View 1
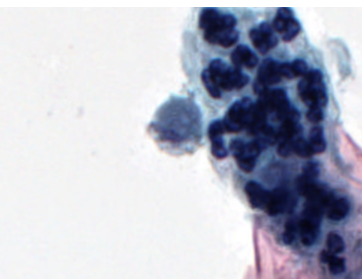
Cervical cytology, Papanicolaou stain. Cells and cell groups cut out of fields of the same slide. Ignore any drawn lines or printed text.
Read as Trichomonas vaginalis.
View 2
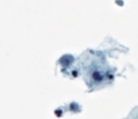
Seen here: Trichomonas vaginalis (category: organism).
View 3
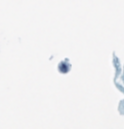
Trichomonas vaginalis. Category: organism.
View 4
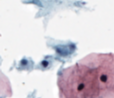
The finding here is Trichomonas vaginalis.
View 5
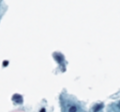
The finding here is Trichomonas vaginalis.
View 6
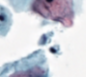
Trichomonas vaginalis. Category: organism.
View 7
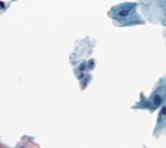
Trichomonas vaginalis.
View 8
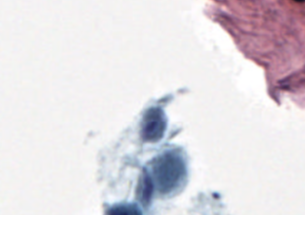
Trichomonas vaginalis.